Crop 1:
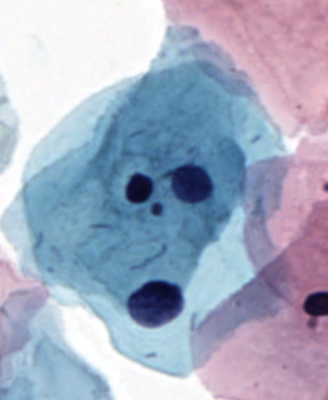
Papanicolaou-stained cervical cytology.
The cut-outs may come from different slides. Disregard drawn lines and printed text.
Read as intermediate squamous cell(s).
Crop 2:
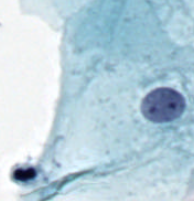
This shows intermediate squamous cell(s).
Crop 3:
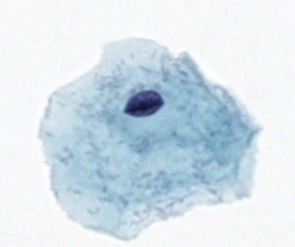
The finding here is intermediate squamous cell(s).